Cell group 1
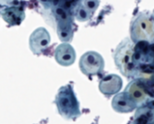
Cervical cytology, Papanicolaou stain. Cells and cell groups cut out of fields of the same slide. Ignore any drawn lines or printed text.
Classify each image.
Parabasal cell(s). Category: normal cellular component.
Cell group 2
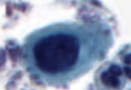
The finding here is high-grade squamous intraepithelial lesion (HSIL).
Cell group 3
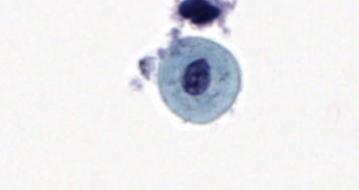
Read as parabasal cell(s).
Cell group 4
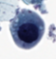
The finding here is high-grade squamous intraepithelial lesion (HSIL).
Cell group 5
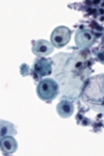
Interpretation: parabasal cell(s).
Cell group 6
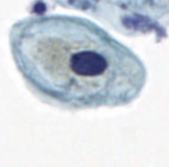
The finding here is parabasal cell(s).
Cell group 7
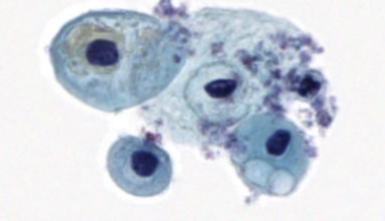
Interpretation: parabasal cell(s).
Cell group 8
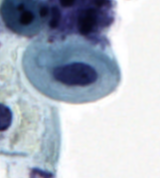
The finding here is parabasal cell(s).